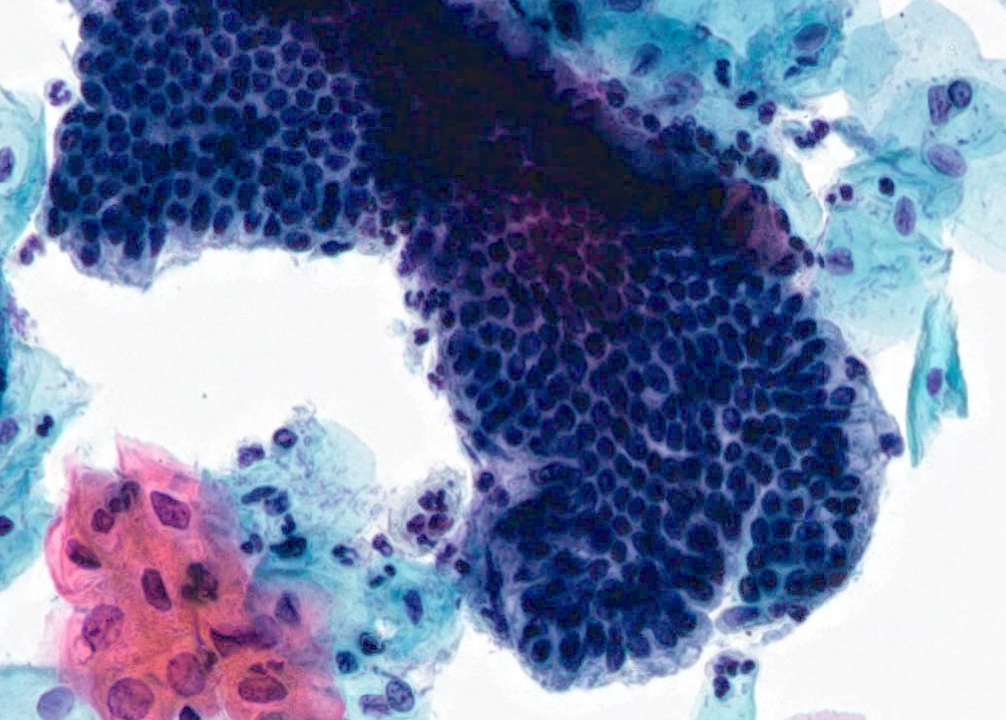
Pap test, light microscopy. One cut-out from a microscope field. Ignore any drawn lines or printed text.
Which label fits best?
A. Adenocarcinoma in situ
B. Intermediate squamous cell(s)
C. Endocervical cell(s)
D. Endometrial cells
C. Endocervical cell(s)